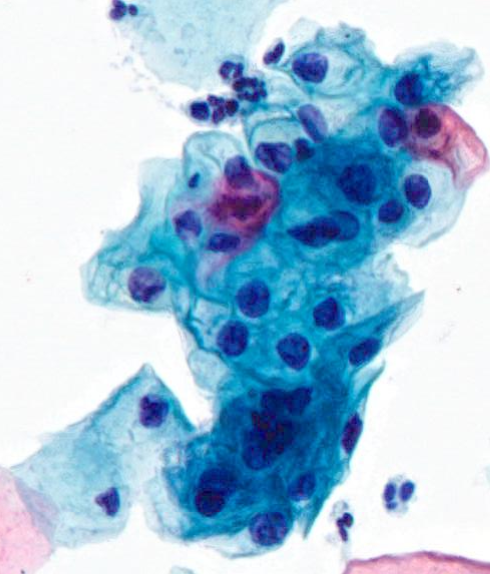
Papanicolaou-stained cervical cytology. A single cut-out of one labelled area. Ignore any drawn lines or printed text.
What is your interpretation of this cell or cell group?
This shows atypical squamous cells of undetermined significance (ASC-US).